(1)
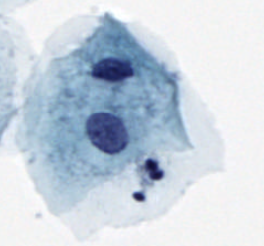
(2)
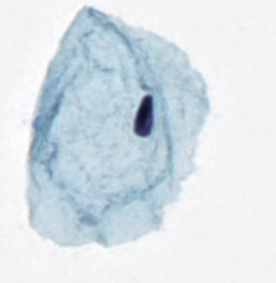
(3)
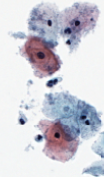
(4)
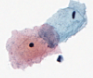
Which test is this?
Cervical cytology, Papanicolaou stain.
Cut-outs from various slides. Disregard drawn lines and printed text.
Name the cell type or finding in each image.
Image 1: intermediate squamous cell(s)
Image 2: intermediate squamous cell(s)
Image 3: Gardnerella vaginalis (shift in flora suggestive of bacterial vaginosis)
Image 4: superficial squamous cell(s)